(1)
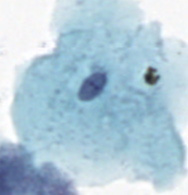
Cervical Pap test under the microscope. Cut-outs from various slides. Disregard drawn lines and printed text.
Finding: intermediate squamous cell(s)
Category: normal cellular component
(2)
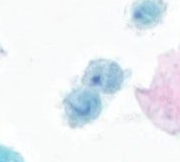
Finding: Trichomonas vaginalis
Category: organism
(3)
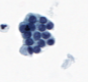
Finding: endocervical glandular cell(s)
Category: normal cellular component
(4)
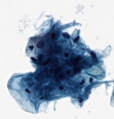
Finding: squamous cell(s) with repair
Category: non-neoplastic finding
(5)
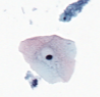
Finding: superficial squamous cell(s)
Category: normal cellular component